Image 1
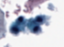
Cervical cytology, Papanicolaou stain.
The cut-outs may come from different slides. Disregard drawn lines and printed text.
Interpretation: squamous metaplasia.
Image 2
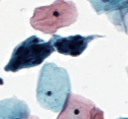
Endocervical glandular cell(s). Category: normal cellular component.
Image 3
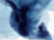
Seen here: ASC-H (category: epithelial cell abnormality, squamous).
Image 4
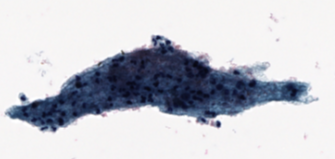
Polymorphonuclear neutrophil(s).
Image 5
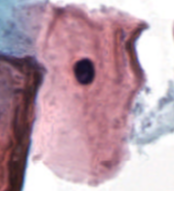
The finding here is superficial squamous cell(s).
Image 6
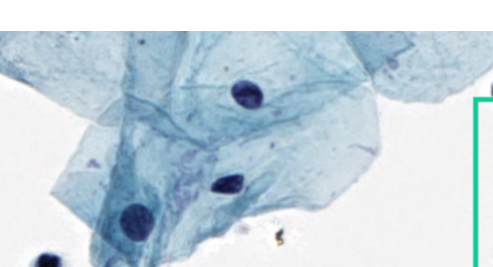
Intermediate squamous cell(s). Category: normal cellular component.